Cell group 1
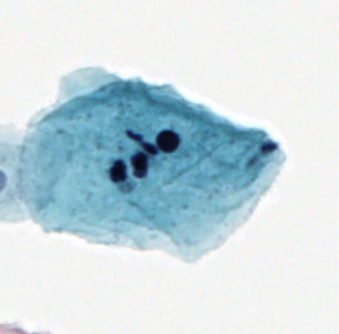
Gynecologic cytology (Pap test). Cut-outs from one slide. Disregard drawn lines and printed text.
Finding: superficial squamous cell(s)
Category: normal cellular component
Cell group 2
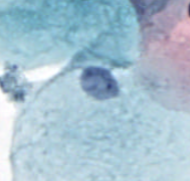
Finding: intermediate squamous cell(s)
Category: normal cellular component
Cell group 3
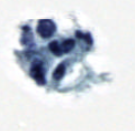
Finding: polymorphonuclear neutrophil(s)
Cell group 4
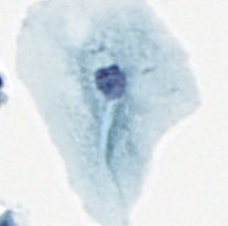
Finding: intermediate squamous cell(s)
Category: normal cellular component
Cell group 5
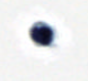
Finding: polymorphonuclear neutrophil(s)